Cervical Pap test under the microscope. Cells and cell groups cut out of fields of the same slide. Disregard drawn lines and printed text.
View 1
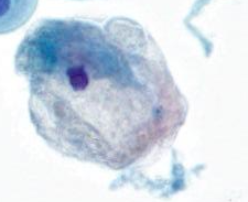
The finding here is superficial squamous cell(s).
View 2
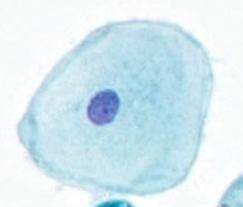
Interpretation: intermediate squamous cell(s).
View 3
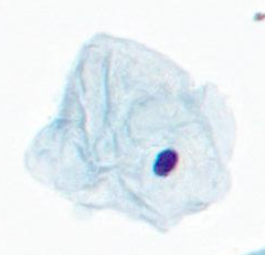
Superficial squamous cell(s).
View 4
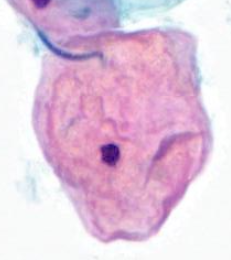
Superficial squamous cell(s).